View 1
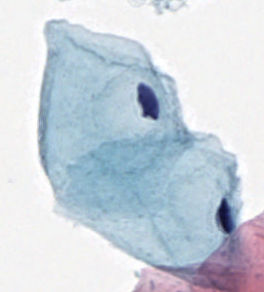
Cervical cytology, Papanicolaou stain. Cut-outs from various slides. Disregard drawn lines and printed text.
Intermediate squamous cell(s).
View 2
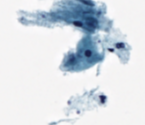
Trichomonas vaginalis.
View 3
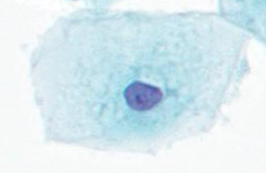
Intermediate squamous cell(s).